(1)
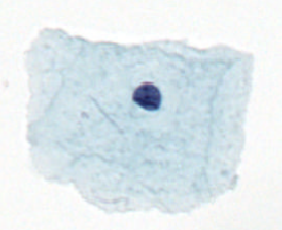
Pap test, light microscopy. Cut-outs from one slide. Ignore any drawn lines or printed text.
Seen here: superficial squamous cell(s) (category: normal cellular component).
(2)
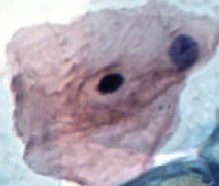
Interpretation: superficial squamous cell(s).
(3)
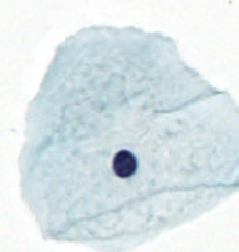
The finding here is superficial squamous cell(s).
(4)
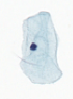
Read as superficial squamous cell(s).
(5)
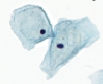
Interpretation: intermediate squamous cell(s).
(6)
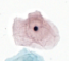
Interpretation: superficial squamous cell(s).